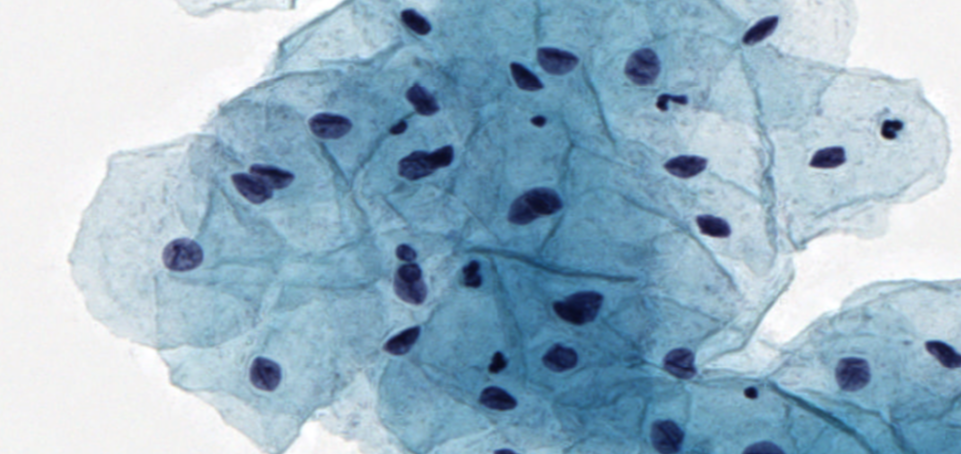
Cervical cytology, Papanicolaou stain.
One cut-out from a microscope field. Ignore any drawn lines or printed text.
Finding: intermediate squamous cell(s)
Category: normal cellular component